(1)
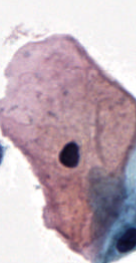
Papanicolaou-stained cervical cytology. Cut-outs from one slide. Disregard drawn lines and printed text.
This shows superficial squamous cell(s).
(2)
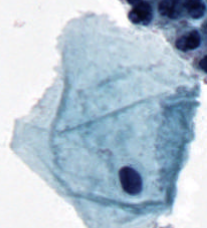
This shows intermediate squamous cell(s).
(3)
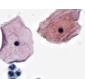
Read as superficial squamous cell(s).
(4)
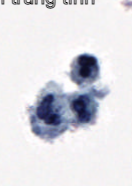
Interpretation: polymorphonuclear neutrophil(s).
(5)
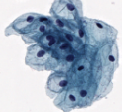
Seen here: squamous cell(s) with repair (category: non-neoplastic finding).
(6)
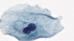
Seen here: squamous cell(s) with repair (category: non-neoplastic finding).
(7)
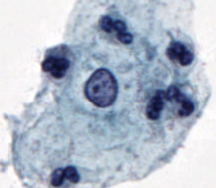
This shows squamous cell(s) with repair.
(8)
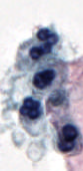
Interpretation: polymorphonuclear neutrophil(s).